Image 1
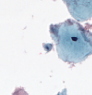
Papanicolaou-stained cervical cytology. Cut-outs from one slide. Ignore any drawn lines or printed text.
Trichomonas vaginalis. Category: organism.
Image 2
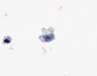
Interpretation: Trichomonas vaginalis.
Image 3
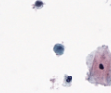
Trichomonas vaginalis.